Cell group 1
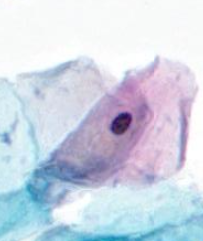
Pap test, light microscopy.
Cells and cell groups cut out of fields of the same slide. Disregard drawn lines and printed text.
Superficial squamous cell(s). Category: normal cellular component.
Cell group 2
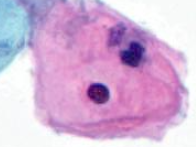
Interpretation: superficial squamous cell(s).
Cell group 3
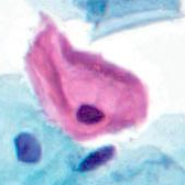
Superficial squamous cell(s).
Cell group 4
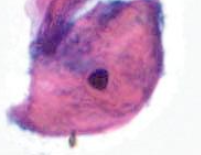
Superficial squamous cell(s).
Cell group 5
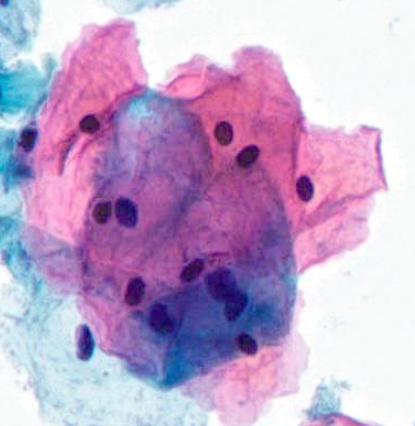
Seen here: superficial squamous cell(s) (category: normal cellular component).
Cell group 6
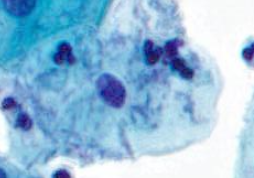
The finding here is Gardnerella vaginalis.
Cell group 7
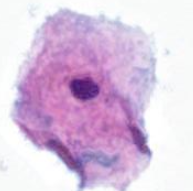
Seen here: Gardnerella vaginalis (category: organism).
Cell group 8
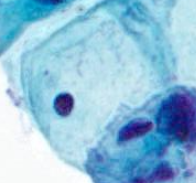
Interpretation: superficial squamous cell(s).